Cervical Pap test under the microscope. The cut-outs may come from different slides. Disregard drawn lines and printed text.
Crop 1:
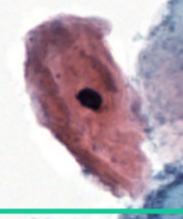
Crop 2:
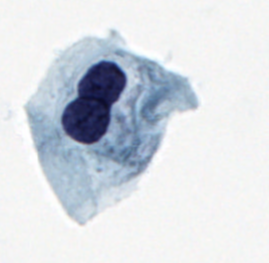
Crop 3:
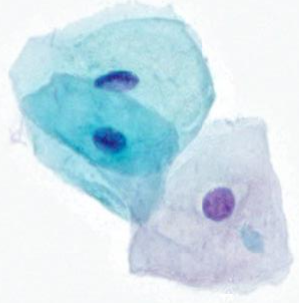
Crop 1: superficial squamous cell(s)
Crop 2: ASC-US
Crop 3: intermediate squamous cell(s)